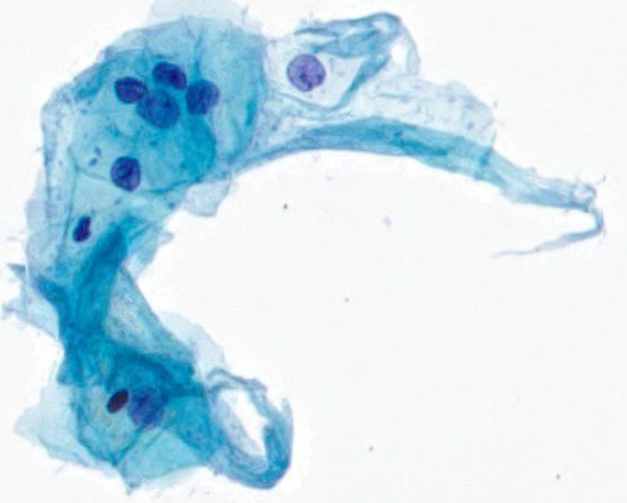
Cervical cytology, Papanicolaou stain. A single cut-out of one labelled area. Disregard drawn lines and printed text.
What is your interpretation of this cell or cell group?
Interpretation: intermediate squamous cell(s).